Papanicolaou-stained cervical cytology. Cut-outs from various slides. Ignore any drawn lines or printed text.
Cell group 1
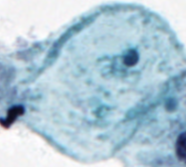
The finding here is superficial squamous cell(s).
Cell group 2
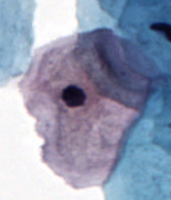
Superficial squamous cell(s).
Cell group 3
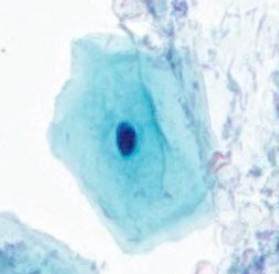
Interpretation: superficial squamous cell(s).
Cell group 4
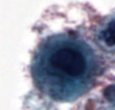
Basal cell(s). Category: normal cellular component.
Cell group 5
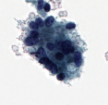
High-grade squamous intraepithelial lesion (HSIL). Category: epithelial cell abnormality, squamous.
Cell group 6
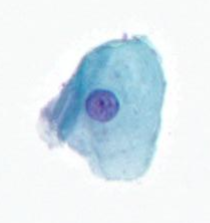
This shows intermediate squamous cell(s).
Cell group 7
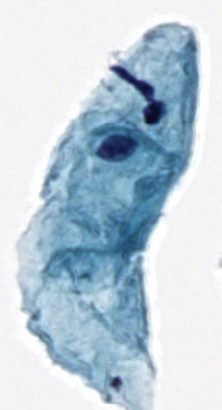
This shows intermediate squamous cell(s).
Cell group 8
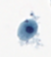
Seen here: squamous metaplasia (category: non-neoplastic finding).